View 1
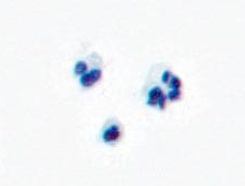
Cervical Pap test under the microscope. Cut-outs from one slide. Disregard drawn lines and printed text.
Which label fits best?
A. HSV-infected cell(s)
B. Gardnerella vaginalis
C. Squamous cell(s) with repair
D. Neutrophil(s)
D. Neutrophil(s)
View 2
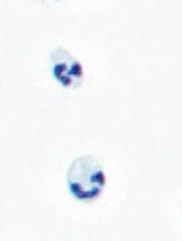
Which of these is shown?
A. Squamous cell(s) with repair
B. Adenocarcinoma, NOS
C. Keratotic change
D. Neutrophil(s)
D. Neutrophil(s)